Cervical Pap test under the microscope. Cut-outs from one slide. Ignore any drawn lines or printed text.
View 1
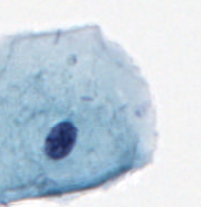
This shows intermediate squamous cell(s).
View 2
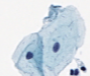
Intermediate squamous cell(s). Category: normal cellular component.
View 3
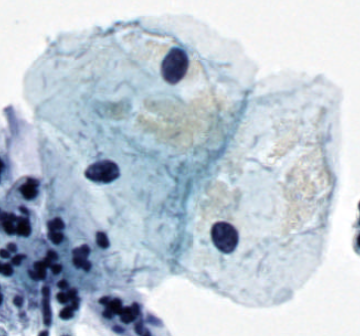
Read as intermediate squamous cell(s).
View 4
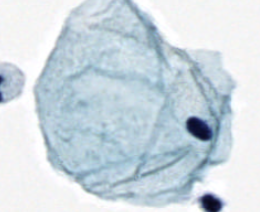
This shows superficial squamous cell(s).